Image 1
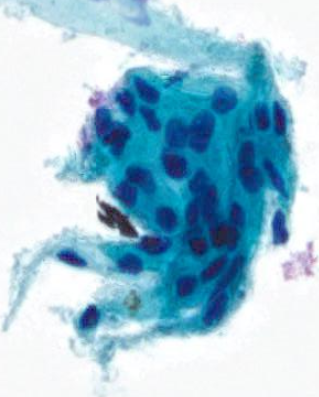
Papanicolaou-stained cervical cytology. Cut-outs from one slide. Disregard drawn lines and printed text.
Finding: squamous metaplasia
Category: non-neoplastic finding
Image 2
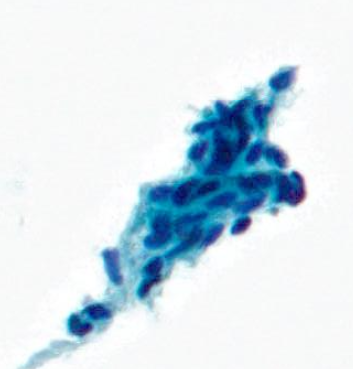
Finding: squamous metaplasia
Category: non-neoplastic finding
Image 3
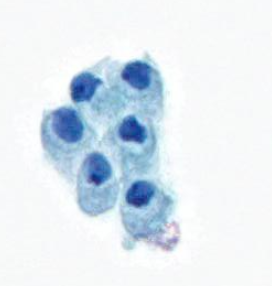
Finding: endocervical cell(s)
Category: normal cellular component
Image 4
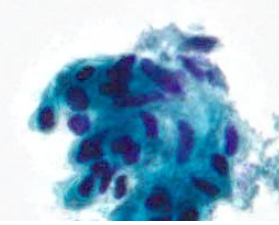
Finding: squamous metaplasia
Category: non-neoplastic finding
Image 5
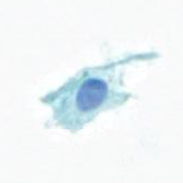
Finding: intermediate squamous cell(s)
Category: normal cellular component
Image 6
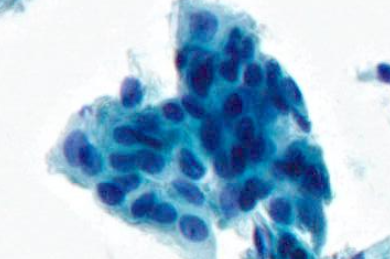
Finding: squamous metaplasia
Category: non-neoplastic finding